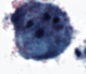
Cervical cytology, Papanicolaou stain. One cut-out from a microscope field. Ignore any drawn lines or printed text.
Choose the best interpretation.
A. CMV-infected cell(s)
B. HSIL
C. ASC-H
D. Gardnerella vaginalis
D. Gardnerella vaginalis